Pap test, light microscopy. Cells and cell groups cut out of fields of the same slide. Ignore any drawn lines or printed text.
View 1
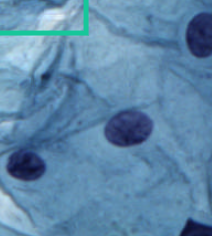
Interpretation: intermediate squamous cell(s).
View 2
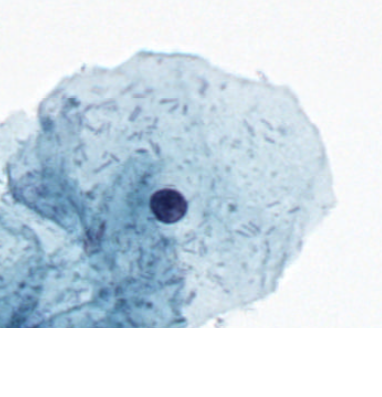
Intermediate squamous cell(s).
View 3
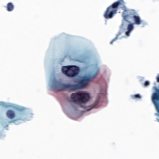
The finding here is LSIL.
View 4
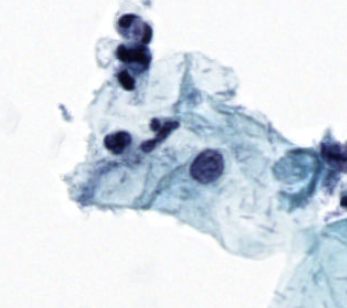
Read as intermediate squamous cell(s).
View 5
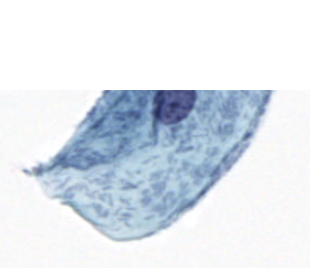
Seen here: intermediate squamous cell(s) (category: normal cellular component).
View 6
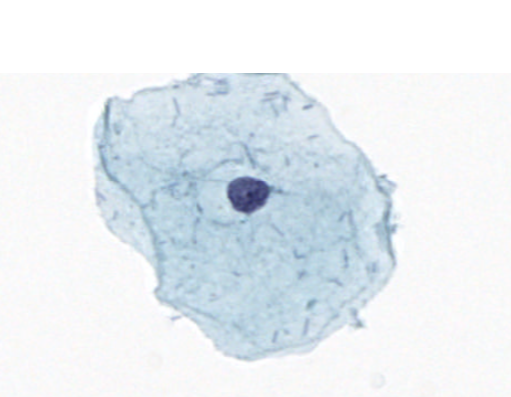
Read as intermediate squamous cell(s).